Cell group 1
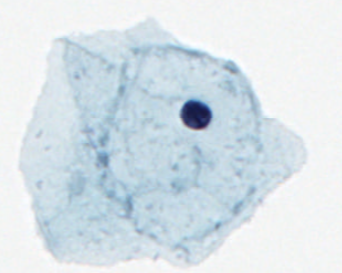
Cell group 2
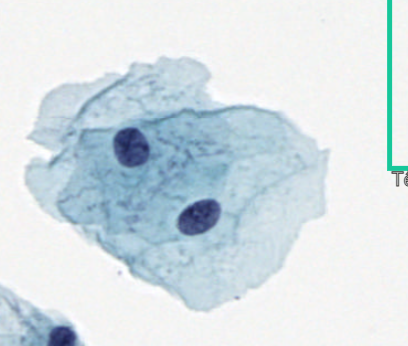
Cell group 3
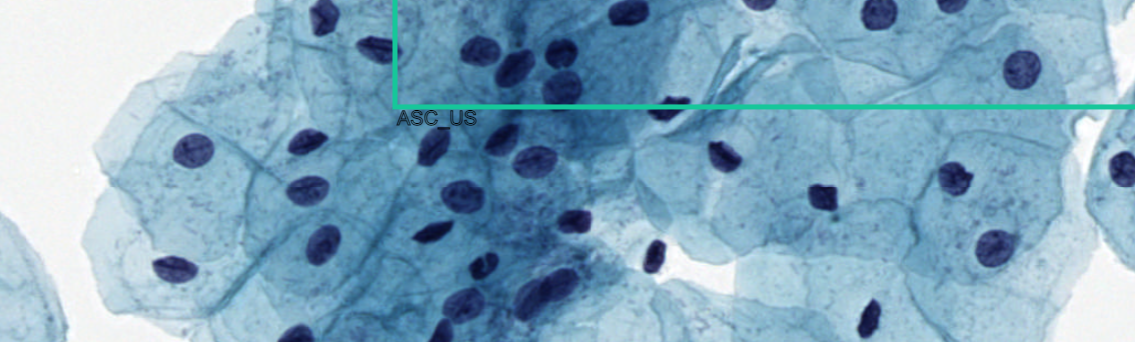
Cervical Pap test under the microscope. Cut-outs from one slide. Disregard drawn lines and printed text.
Cell group 1: intermediate squamous cell(s)
Cell group 2: intermediate squamous cell(s)
Cell group 3: intermediate squamous cell(s)